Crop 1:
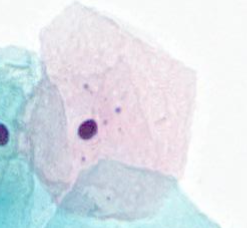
Gynecologic cytology (Pap test).
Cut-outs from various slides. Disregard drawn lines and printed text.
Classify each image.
Seen here: superficial squamous cell(s) (category: normal cellular component).
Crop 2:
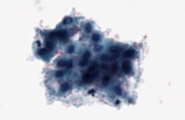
Interpretation: parabasal cell(s).
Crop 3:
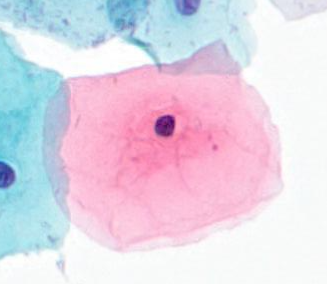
Superficial squamous cell(s). Category: normal cellular component.